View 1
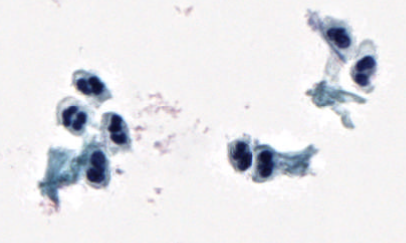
Gynecologic cytology (Pap test).
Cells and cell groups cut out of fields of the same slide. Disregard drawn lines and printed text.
Neutrophil(s).
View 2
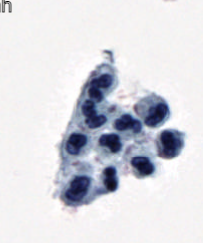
This shows neutrophil(s).
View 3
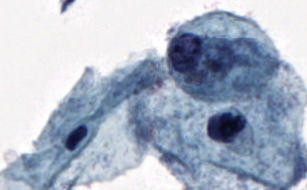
Seen here: intermediate squamous cell(s) (category: normal cellular component).
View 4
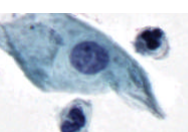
Read as intermediate squamous cell(s).
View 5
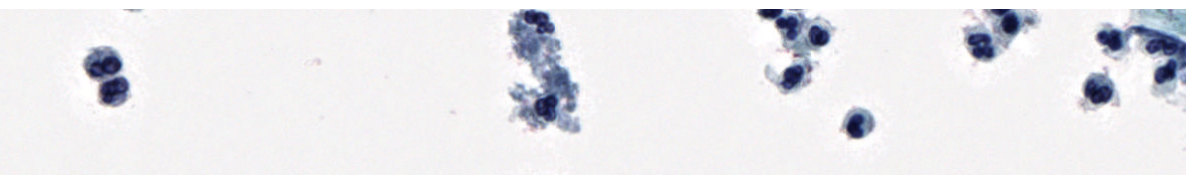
Read as neutrophil(s).
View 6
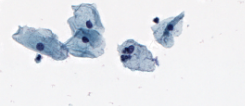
Seen here: intermediate squamous cell(s) (category: normal cellular component).
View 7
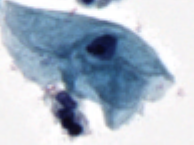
Seen here: squamous cell(s) with repair (category: non-neoplastic finding).
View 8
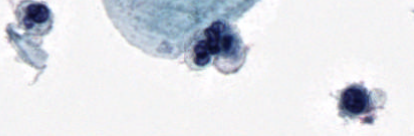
The finding here is neutrophil(s).